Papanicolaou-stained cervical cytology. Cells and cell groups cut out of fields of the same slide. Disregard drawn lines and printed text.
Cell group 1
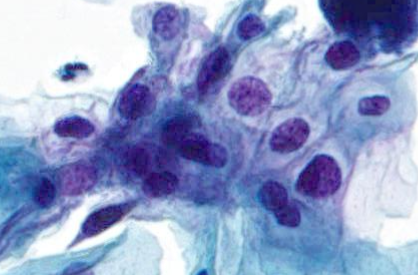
This shows low-grade squamous intraepithelial lesion (LSIL).
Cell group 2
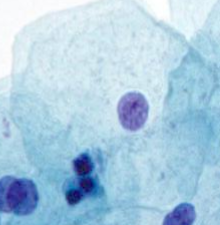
Interpretation: intermediate squamous cell(s).
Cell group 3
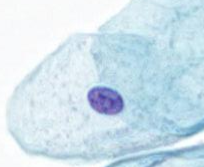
This shows intermediate squamous cell(s).
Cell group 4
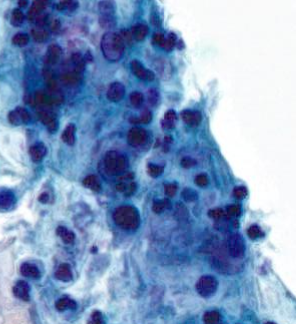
Interpretation: HSIL.
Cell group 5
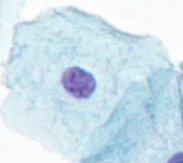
This shows intermediate squamous cell(s).